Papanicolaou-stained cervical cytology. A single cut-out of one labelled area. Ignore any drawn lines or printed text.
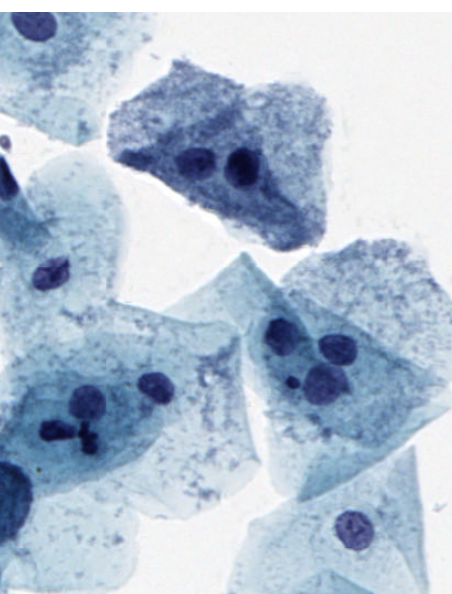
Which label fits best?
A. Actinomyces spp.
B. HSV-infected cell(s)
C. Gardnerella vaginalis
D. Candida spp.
C. Gardnerella vaginalis